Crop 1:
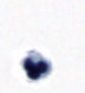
Pap test, light microscopy.
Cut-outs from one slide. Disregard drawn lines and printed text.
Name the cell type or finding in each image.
Interpretation: polymorphonuclear neutrophil(s).
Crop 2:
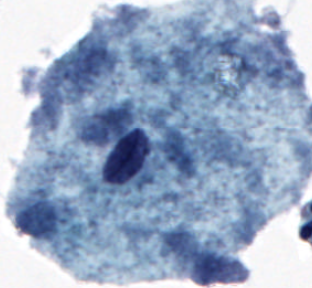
Seen here: Gardnerella vaginalis (shift in flora suggestive of bacterial vaginosis) (category: organism).
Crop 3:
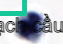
Read as polymorphonuclear neutrophil(s).
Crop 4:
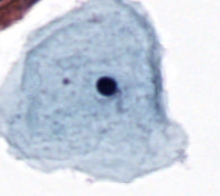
Interpretation: superficial squamous cell(s).
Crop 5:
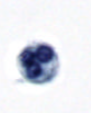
The finding here is polymorphonuclear neutrophil(s).